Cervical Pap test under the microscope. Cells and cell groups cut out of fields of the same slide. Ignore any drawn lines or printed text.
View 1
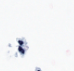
{"finding": "neutrophil(s)"}
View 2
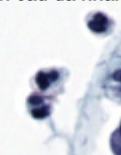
{"finding": "neutrophil(s)"}
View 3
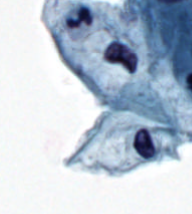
{"finding": "intermediate squamous cell(s)", "category": "normal cellular component"}
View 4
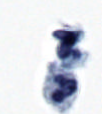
{"finding": "neutrophil(s)"}
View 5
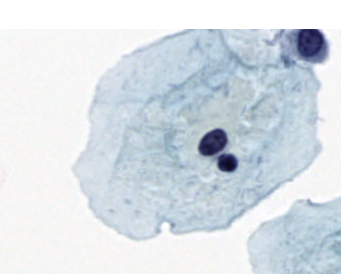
{"finding": "intermediate squamous cell(s)", "category": "normal cellular component"}